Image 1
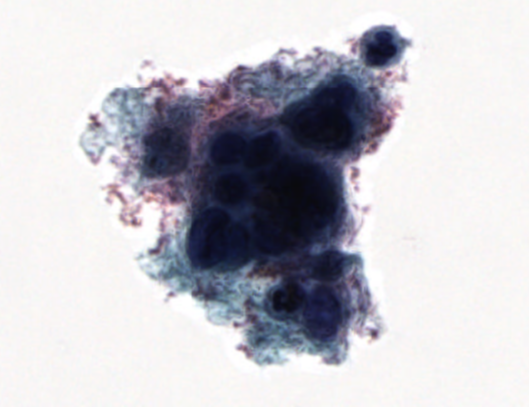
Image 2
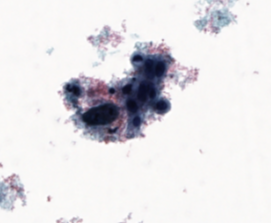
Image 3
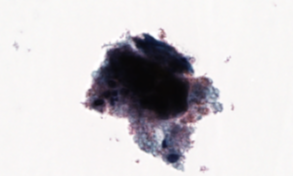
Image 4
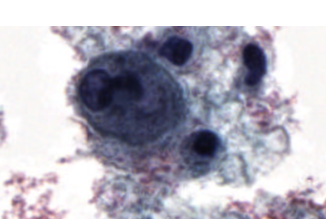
Papanicolaou-stained cervical cytology.
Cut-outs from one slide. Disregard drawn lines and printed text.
Image 1: squamous cell carcinoma
Image 2: squamous cell carcinoma
Image 3: squamous cell carcinoma
Image 4: squamous cell carcinoma